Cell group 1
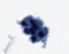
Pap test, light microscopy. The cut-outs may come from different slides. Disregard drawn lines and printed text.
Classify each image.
Read as endocervical glandular cell(s).
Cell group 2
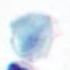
Seen here: Trichomonas vaginalis (category: organism).